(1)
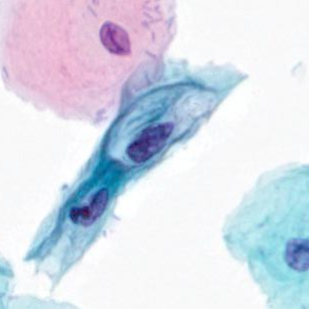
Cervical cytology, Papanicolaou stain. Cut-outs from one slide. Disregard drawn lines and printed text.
{"finding": "LSIL", "category": "epithelial cell abnormality, squamous"}
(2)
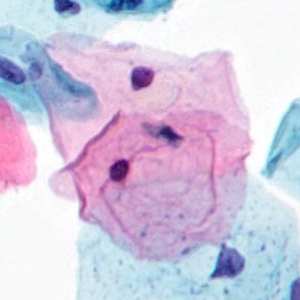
{"finding": "superficial squamous cell(s)", "category": "normal cellular component"}